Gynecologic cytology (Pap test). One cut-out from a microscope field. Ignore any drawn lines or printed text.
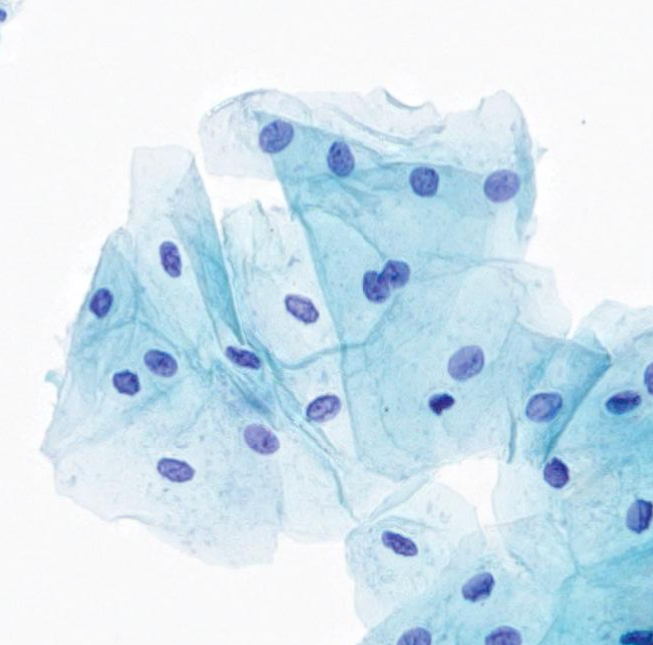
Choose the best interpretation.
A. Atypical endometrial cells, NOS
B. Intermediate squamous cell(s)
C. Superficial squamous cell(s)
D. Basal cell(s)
B. Intermediate squamous cell(s)